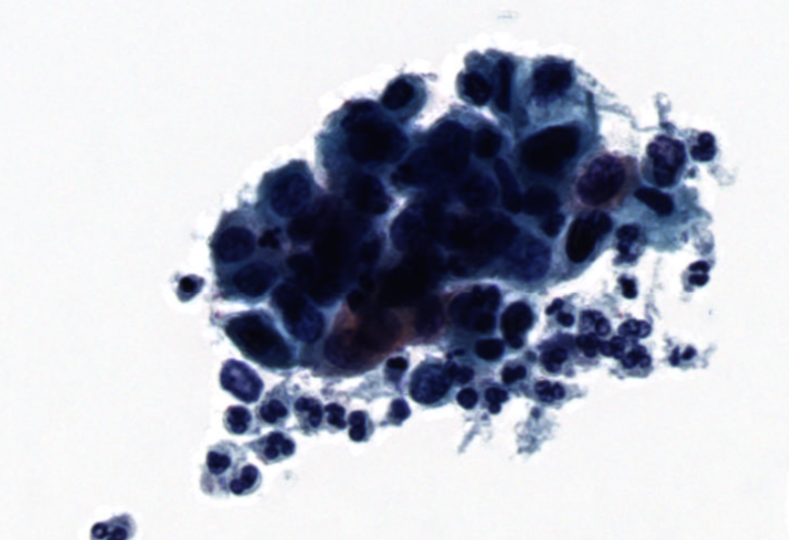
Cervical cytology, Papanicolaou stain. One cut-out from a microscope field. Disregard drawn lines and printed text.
The finding here is squamous cell carcinoma (SCC).